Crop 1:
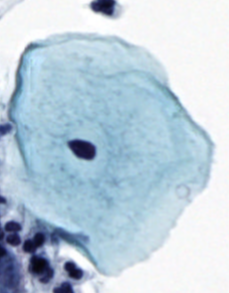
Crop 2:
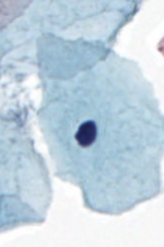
Gynecologic cytology (Pap test).
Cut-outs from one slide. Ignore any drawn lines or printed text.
Crop 1: superficial squamous cell(s)
Crop 2: superficial squamous cell(s)